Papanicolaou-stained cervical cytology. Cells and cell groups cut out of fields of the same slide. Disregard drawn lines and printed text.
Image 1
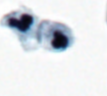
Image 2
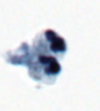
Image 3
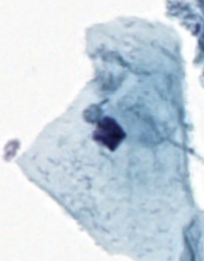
Image 1: polymorphonuclear neutrophil(s)
Image 2: polymorphonuclear neutrophil(s)
Image 3: superficial squamous cell(s)